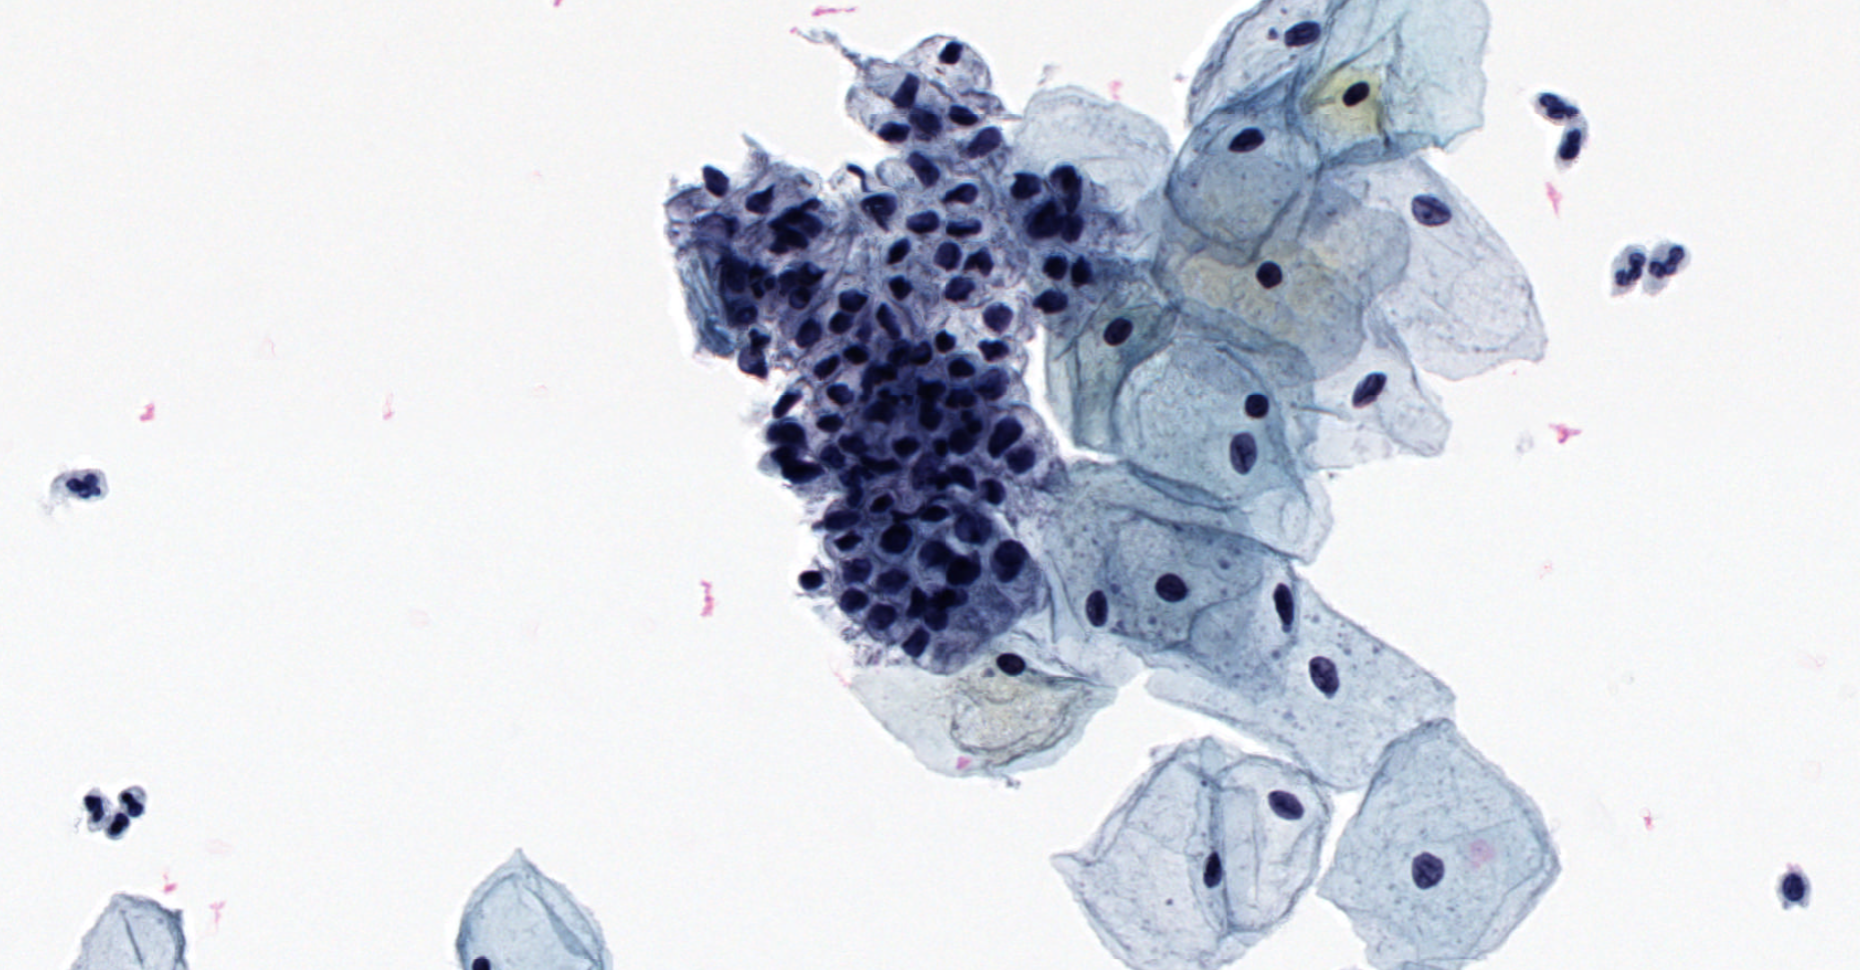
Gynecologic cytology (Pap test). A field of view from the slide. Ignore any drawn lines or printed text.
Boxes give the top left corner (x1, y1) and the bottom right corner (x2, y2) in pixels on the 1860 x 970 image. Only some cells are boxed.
1. Superficial squamous cell(s): x1=450, y1=836, x2=636, y2=967
2. Endocervical cell(s): x1=642, y1=27, x2=1051, y2=670
3. Intermediate squamous cell(s): x1=1062, y1=0, x2=1517, y2=650
4. Intermediate squamous cell(s): x1=1104, y1=740, x2=1318, y2=949
5. Intermediate squamous cell(s): x1=1320, y1=729, x2=1578, y2=952